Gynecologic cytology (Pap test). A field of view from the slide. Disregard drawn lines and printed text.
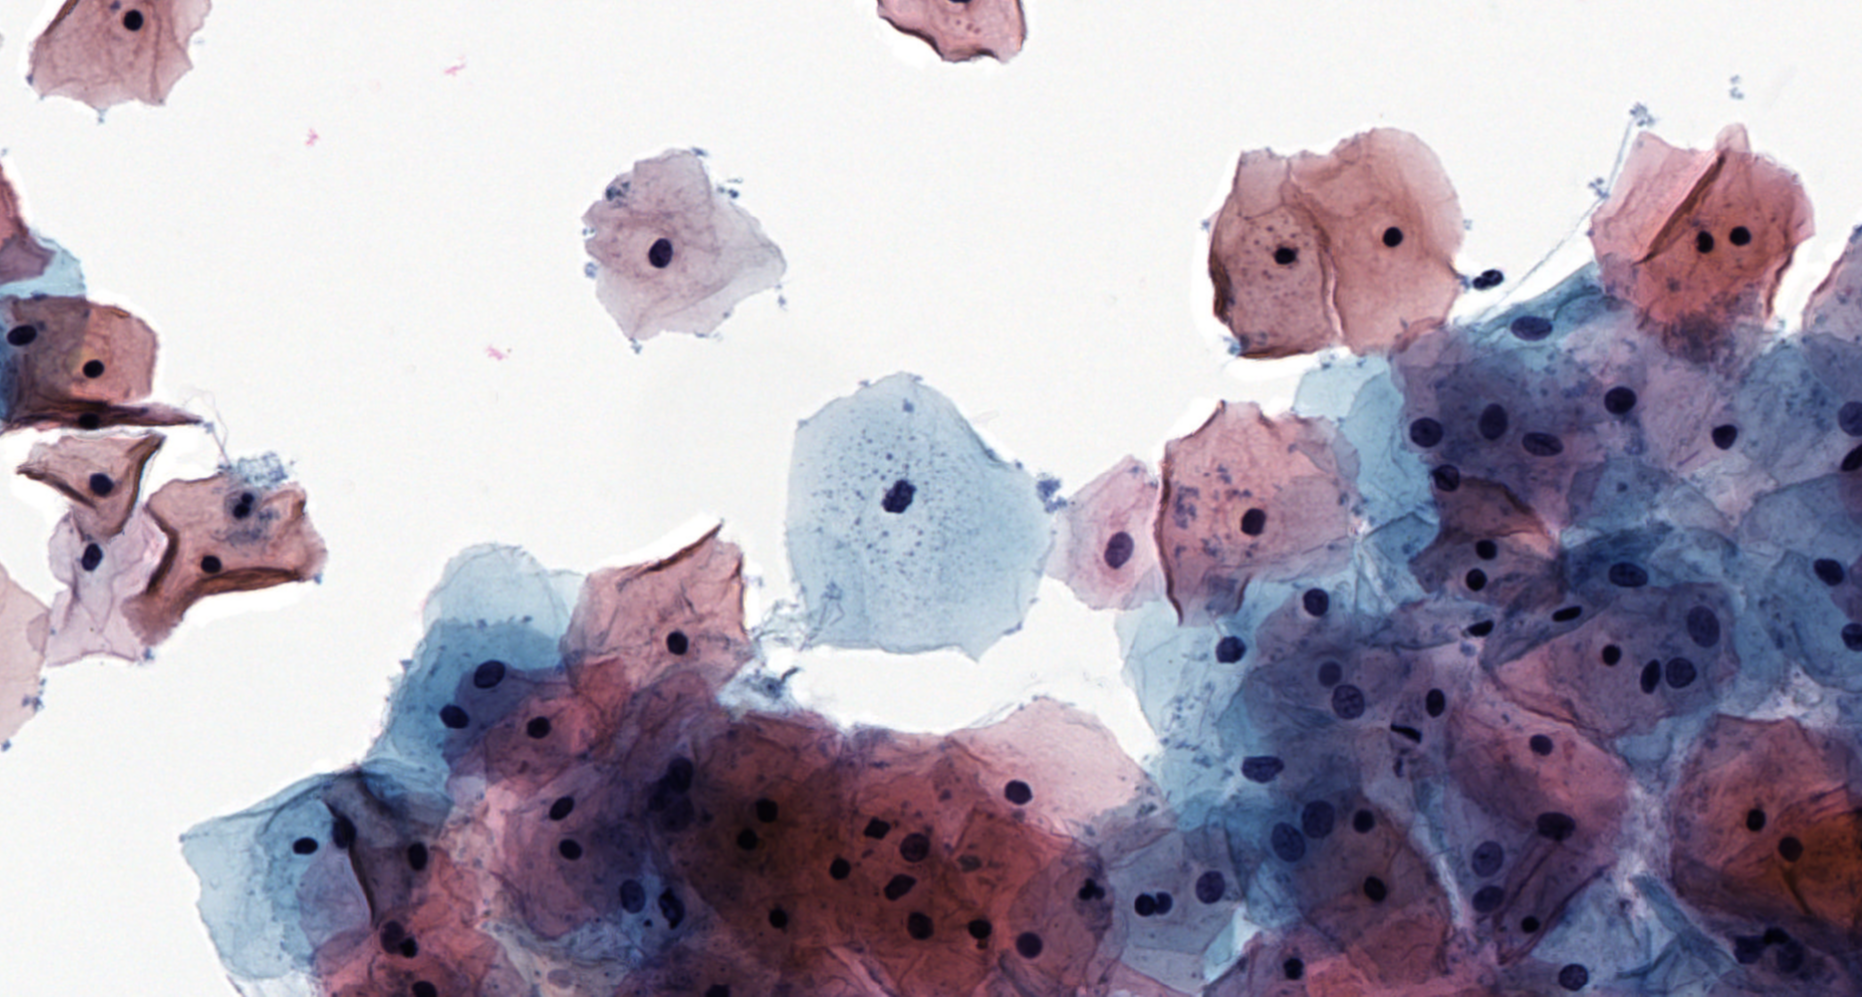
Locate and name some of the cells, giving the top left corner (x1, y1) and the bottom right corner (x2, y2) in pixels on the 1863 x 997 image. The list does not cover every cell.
1. Superficial squamous cell(s): x1=13, y1=379, x2=166, y2=565
2. Superficial squamous cell(s): x1=116, y1=454, x2=361, y2=653
3. Superficial squamous cell(s): x1=547, y1=125, x2=832, y2=364
4. Superficial squamous cell(s): x1=762, y1=366, x2=1086, y2=655
5. Superficial squamous cell(s): x1=1138, y1=370, x2=1381, y2=657
6. Superficial squamous cell(s): x1=1291, y1=103, x2=1537, y2=377